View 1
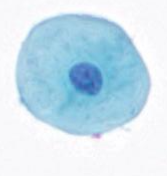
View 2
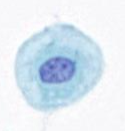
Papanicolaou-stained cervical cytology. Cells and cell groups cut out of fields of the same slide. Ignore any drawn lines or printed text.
View 1: squamous metaplasia
View 2: parabasal cell(s)